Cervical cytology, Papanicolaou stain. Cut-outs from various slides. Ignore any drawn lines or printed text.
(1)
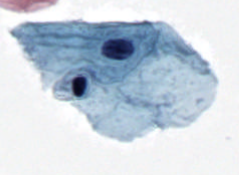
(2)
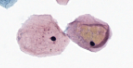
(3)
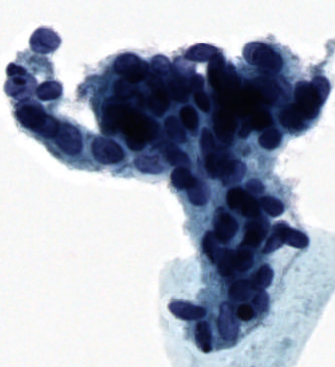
Image 1: intermediate squamous cell(s)
Image 2: superficial squamous cell(s)
Image 3: HSIL